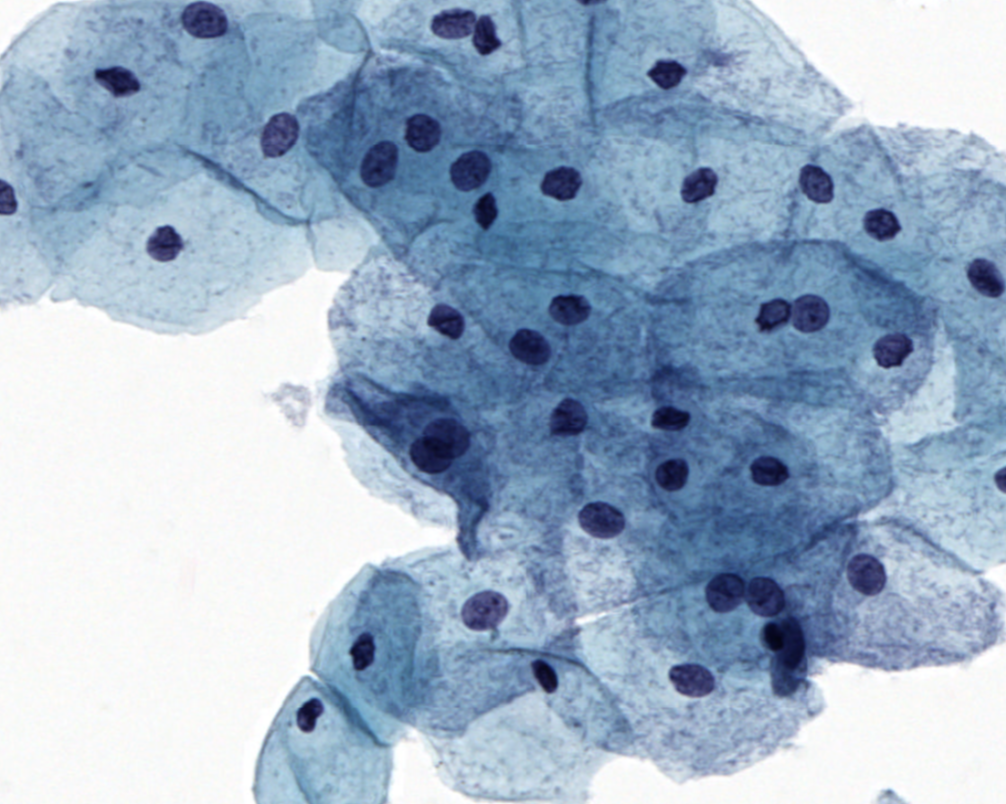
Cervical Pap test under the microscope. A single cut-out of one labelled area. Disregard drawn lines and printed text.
Intermediate squamous cell(s).